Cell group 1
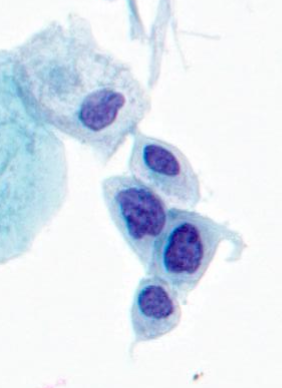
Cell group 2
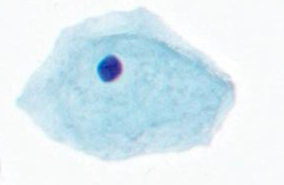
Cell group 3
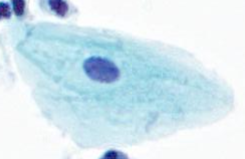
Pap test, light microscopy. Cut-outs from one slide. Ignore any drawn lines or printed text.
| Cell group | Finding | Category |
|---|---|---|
| 1 | high-grade squamous intraepithelial lesion (HSIL) | epithelial cell abnormality, squamous |
| 2 | intermediate squamous cell(s) | normal cellular component |
| 3 | intermediate squamous cell(s) | normal cellular component |